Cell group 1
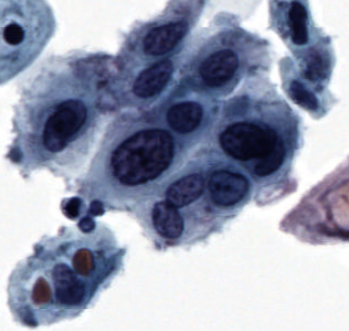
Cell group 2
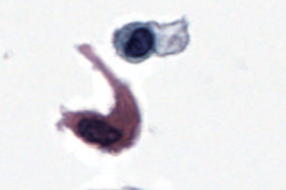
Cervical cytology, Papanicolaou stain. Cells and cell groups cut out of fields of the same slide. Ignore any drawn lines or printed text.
Cell group 1: high-grade squamous intraepithelial lesion (HSIL)
Cell group 2: high-grade squamous intraepithelial lesion (HSIL)